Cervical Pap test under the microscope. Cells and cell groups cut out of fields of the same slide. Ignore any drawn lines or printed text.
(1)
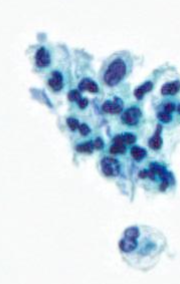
Polymorphonuclear neutrophil(s).
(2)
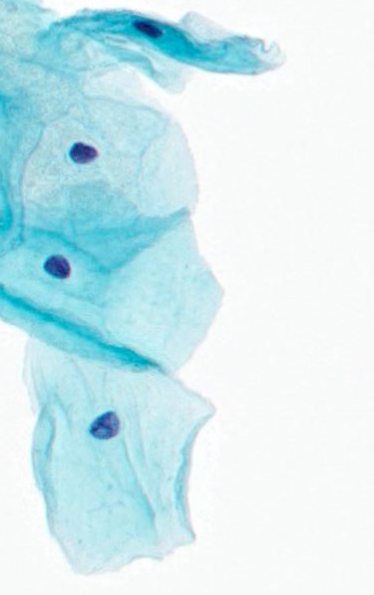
Seen here: intermediate squamous cell(s) (category: normal cellular component).
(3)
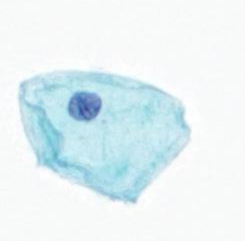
The finding here is intermediate squamous cell(s).
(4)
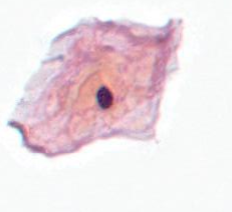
Read as superficial squamous cell(s).
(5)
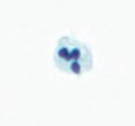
Read as polymorphonuclear neutrophil(s).
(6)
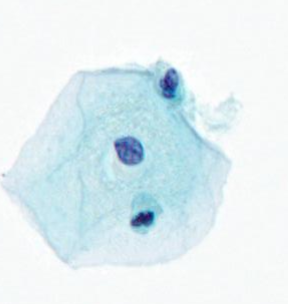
This shows intermediate squamous cell(s).
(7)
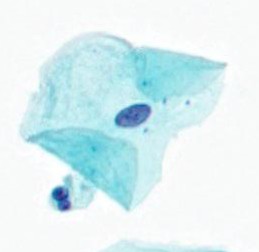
Read as intermediate squamous cell(s).
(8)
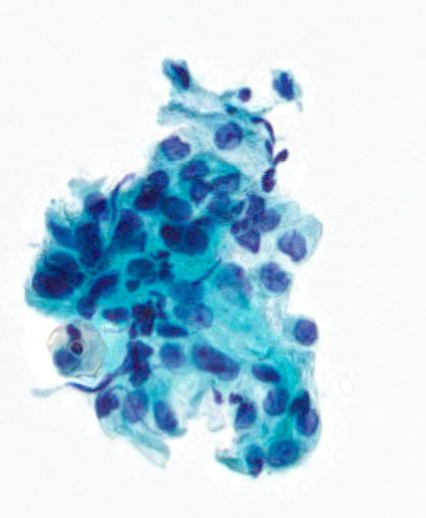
Interpretation: squamous metaplasia.